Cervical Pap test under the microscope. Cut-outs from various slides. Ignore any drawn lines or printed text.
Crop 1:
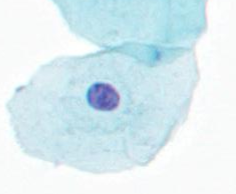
Finding: intermediate squamous cell(s)
Category: normal cellular component
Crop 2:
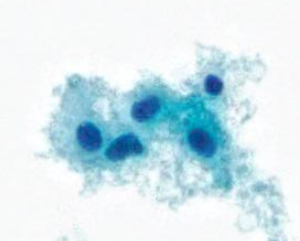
Finding: squamous metaplasia
Category: non-neoplastic finding
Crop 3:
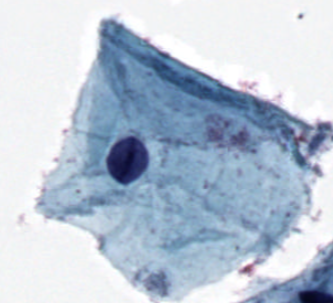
Finding: intermediate squamous cell(s)
Category: normal cellular component
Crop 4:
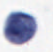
Finding: lymphocyte(s)